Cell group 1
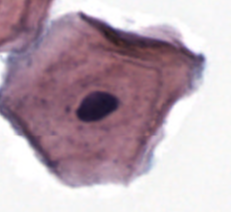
Cervical cytology, Papanicolaou stain.
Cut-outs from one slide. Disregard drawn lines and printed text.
Read as superficial squamous cell(s).
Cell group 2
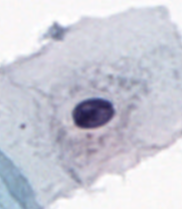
The finding here is superficial squamous cell(s).
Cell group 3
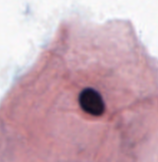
Superficial squamous cell(s). Category: normal cellular component.
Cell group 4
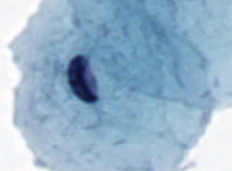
This shows superficial squamous cell(s).
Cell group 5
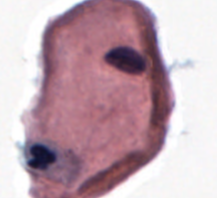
Read as superficial squamous cell(s).
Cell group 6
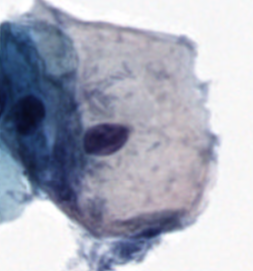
Seen here: superficial squamous cell(s) (category: normal cellular component).
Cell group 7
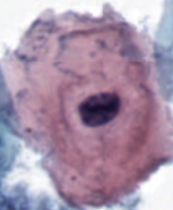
Interpretation: superficial squamous cell(s).
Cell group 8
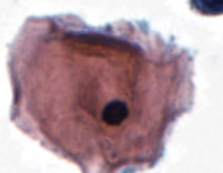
The finding here is superficial squamous cell(s).